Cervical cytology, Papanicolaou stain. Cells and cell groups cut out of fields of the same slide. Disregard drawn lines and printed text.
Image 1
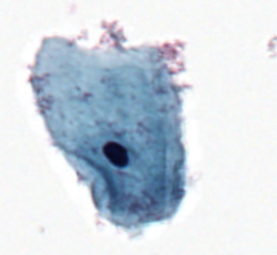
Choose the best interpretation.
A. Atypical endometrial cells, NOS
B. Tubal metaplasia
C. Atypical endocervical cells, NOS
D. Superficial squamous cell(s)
D. Superficial squamous cell(s)
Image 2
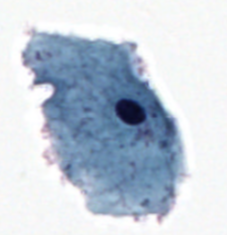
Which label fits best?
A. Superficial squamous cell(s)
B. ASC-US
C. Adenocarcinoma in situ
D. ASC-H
A. Superficial squamous cell(s)